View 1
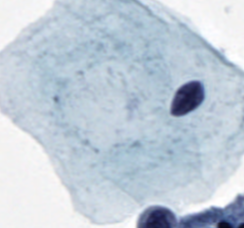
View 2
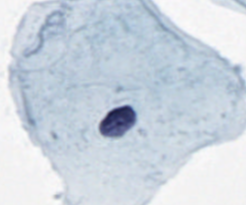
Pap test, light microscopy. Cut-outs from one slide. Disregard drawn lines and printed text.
View 1: intermediate squamous cell(s)
View 2: intermediate squamous cell(s)